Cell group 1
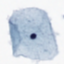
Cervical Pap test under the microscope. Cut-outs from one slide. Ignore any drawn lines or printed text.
This shows superficial squamous cell(s).
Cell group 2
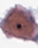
Read as superficial squamous cell(s).
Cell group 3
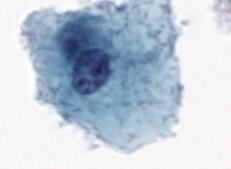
Intermediate squamous cell(s).
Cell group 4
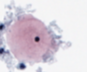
This shows superficial squamous cell(s).
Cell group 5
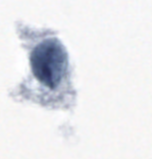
This shows Trichomonas vaginalis.